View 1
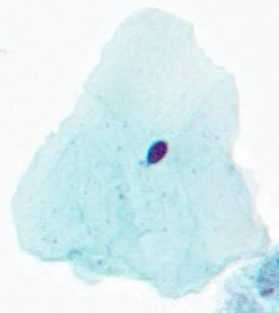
Pap test, light microscopy.
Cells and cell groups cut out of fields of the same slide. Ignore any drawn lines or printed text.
{"finding": "superficial squamous cell(s)", "category": "normal cellular component"}
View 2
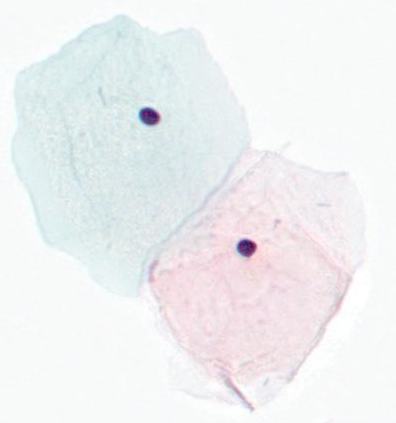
{"finding": "superficial squamous cell(s)", "category": "normal cellular component"}
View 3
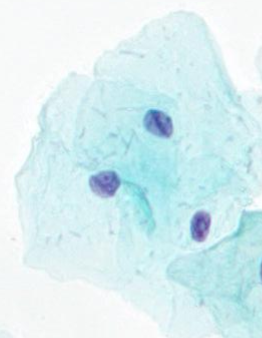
{"finding": "intermediate squamous cell(s)", "category": "normal cellular component"}
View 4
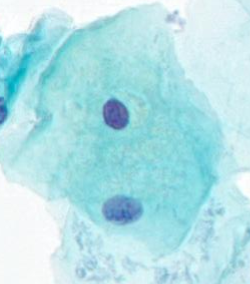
{"finding": "intermediate squamous cell(s)", "category": "normal cellular component"}
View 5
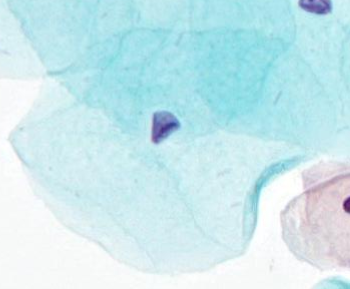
{"finding": "intermediate squamous cell(s)", "category": "normal cellular component"}
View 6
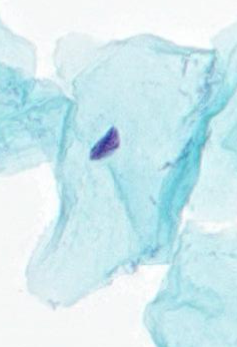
{"finding": "intermediate squamous cell(s)", "category": "normal cellular component"}